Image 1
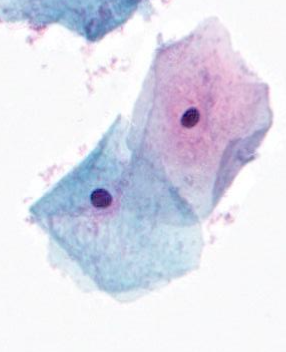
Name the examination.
Cervical cytology, Papanicolaou stain.
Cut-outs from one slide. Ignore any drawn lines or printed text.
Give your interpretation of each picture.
Interpretation: superficial squamous cell(s).
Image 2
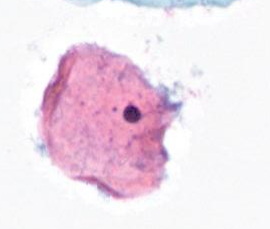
Superficial squamous cell(s).
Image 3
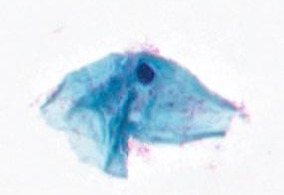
Interpretation: intermediate squamous cell(s).
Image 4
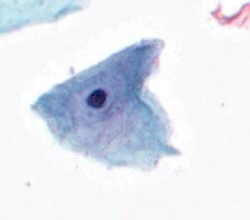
This shows superficial squamous cell(s).